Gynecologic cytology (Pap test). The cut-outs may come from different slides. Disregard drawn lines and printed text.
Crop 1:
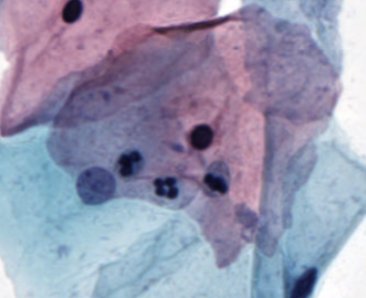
Finding: superficial squamous cell(s)
Category: normal cellular component
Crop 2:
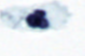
Finding: polymorphonuclear neutrophil(s)
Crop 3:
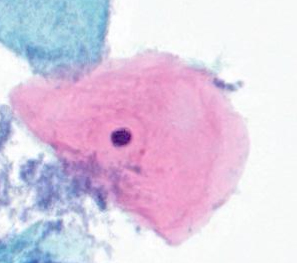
Finding: superficial squamous cell(s)
Category: normal cellular component
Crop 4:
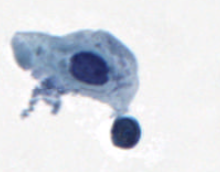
Finding: intermediate squamous cell(s)
Category: normal cellular component
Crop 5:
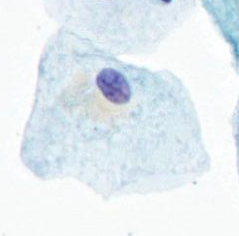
Finding: intermediate squamous cell(s)
Category: normal cellular component